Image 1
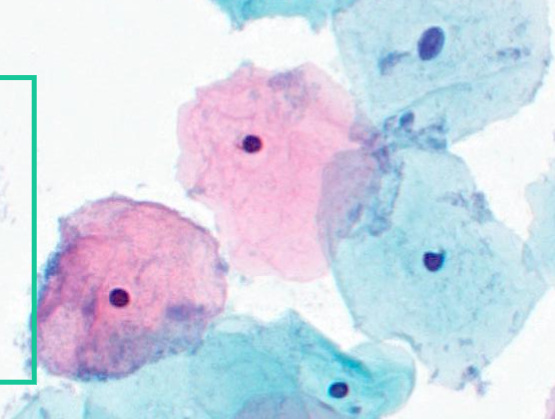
Cervical cytology, Papanicolaou stain.
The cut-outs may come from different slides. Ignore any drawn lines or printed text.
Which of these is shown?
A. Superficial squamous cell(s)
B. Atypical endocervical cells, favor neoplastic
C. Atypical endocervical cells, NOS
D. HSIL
A. Superficial squamous cell(s)
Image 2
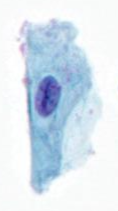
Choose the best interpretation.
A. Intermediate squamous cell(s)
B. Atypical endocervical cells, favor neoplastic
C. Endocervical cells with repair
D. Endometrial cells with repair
A. Intermediate squamous cell(s)
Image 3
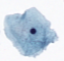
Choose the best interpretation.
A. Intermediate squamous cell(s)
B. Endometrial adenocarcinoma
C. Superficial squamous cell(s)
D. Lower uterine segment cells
C. Superficial squamous cell(s)